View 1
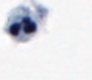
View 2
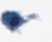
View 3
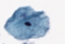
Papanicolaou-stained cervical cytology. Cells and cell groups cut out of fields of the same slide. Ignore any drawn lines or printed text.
View 1: neutrophil(s)
View 2: parabasal cell(s)
View 3: superficial squamous cell(s)